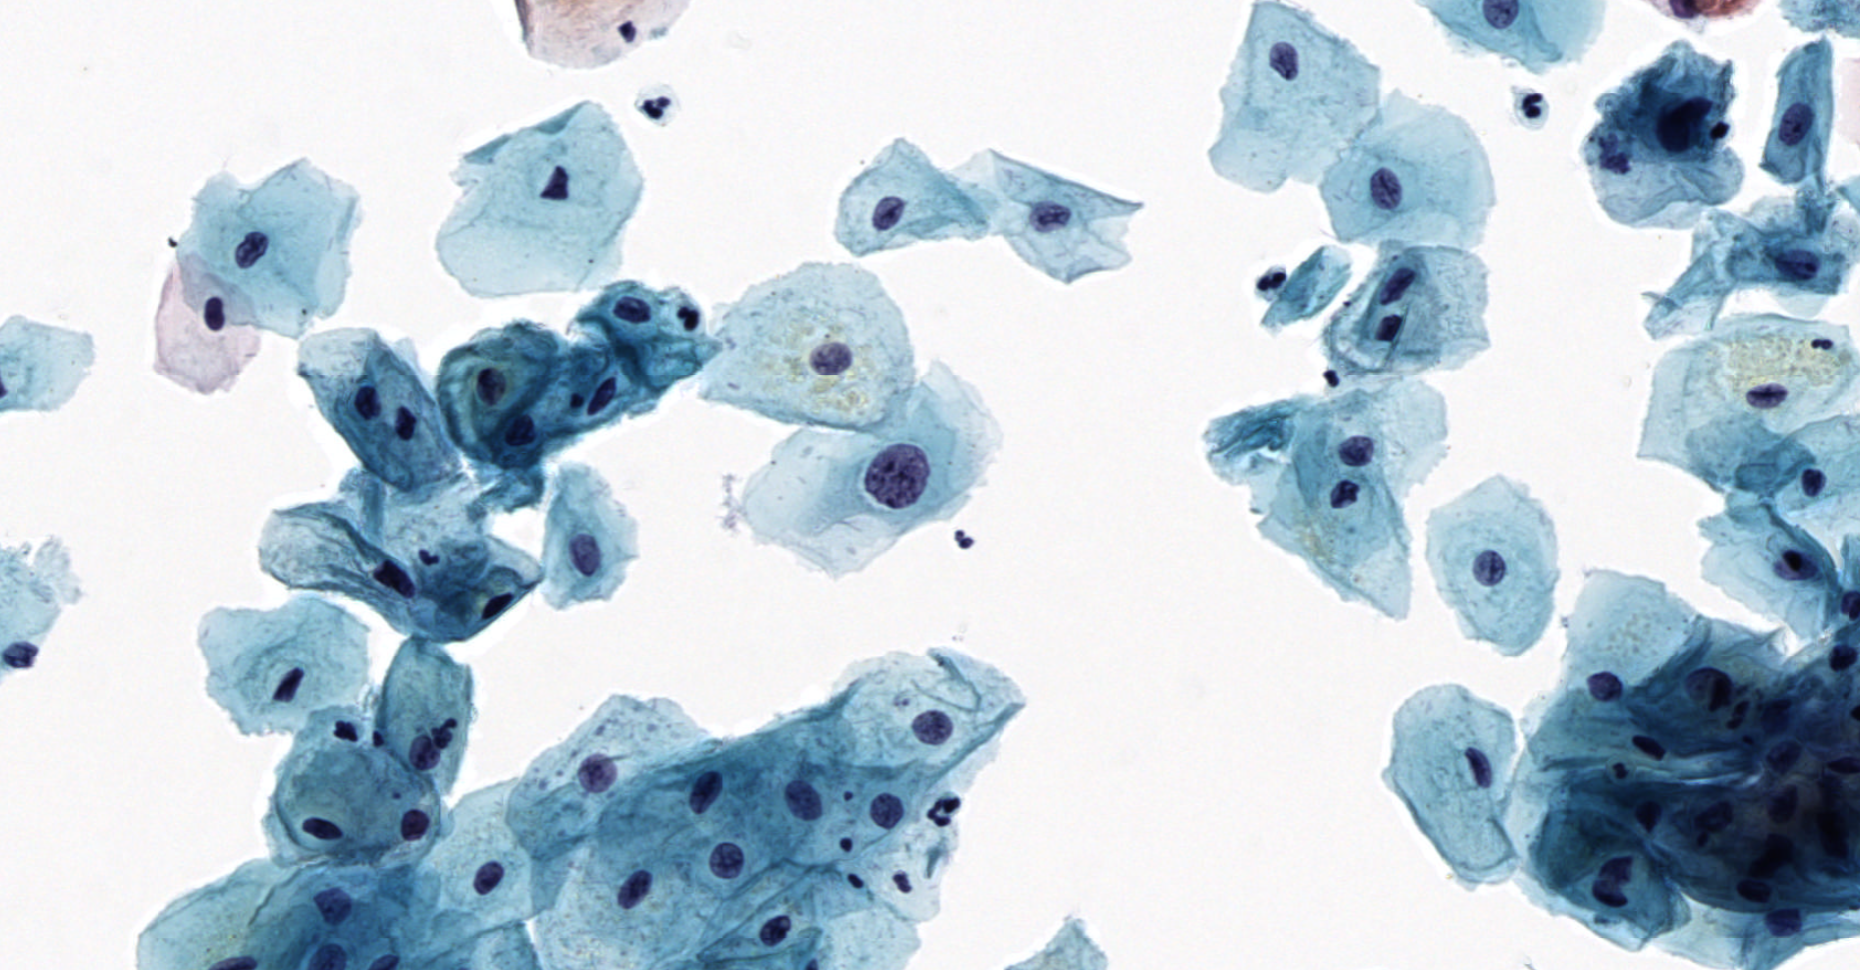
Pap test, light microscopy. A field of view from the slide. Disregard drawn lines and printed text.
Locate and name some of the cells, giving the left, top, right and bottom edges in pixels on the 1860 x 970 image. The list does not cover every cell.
Intermediate squamous cell(s) at left=63, top=132, right=411, bottom=407
Intermediate squamous cell(s) at left=492, top=449, right=811, bottom=613
Intermediate squamous cell(s) at left=673, top=637, right=1086, bottom=941
Low-grade squamous intraepithelial lesion (LSIL) at left=723, top=344, right=999, bottom=584
Intermediate squamous cell(s) at left=824, top=117, right=1029, bottom=294
Intermediate squamous cell(s) at left=1160, top=0, right=1543, bottom=287
Intermediate squamous cell(s) at left=1399, top=464, right=1602, bottom=668
Intermediate squamous cell(s) at left=1600, top=289, right=1858, bottom=534
Intermediate squamous cell(s) at left=1727, top=34, right=1860, bottom=226